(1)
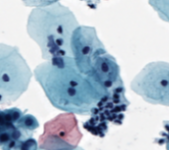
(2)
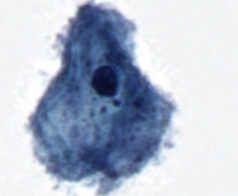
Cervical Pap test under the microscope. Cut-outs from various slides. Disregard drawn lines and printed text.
{"image_1": "intermediate squamous cell(s)", "image_2": "Gardnerella vaginalis"}